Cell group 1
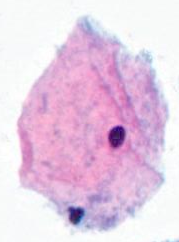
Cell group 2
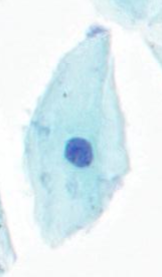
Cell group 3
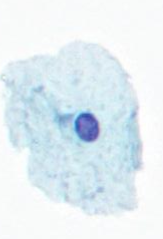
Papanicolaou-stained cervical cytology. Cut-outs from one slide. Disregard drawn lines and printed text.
Cell group 1: superficial squamous cell(s)
Cell group 2: intermediate squamous cell(s)
Cell group 3: intermediate squamous cell(s)